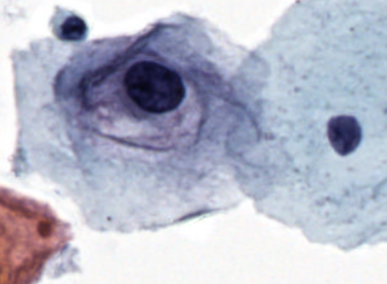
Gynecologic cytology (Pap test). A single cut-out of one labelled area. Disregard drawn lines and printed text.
Low-grade squamous intraepithelial lesion (LSIL). Category: epithelial cell abnormality, squamous.